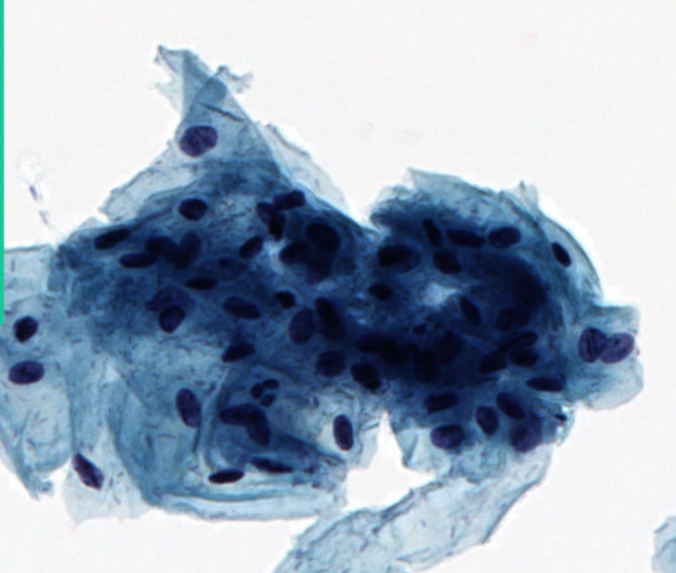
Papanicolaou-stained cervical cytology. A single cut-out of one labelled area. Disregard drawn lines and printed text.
Seen here: squamous cell(s) with repair (category: non-neoplastic finding).